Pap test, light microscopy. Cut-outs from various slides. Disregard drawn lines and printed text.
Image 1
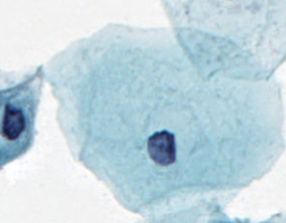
Interpretation: intermediate squamous cell(s).
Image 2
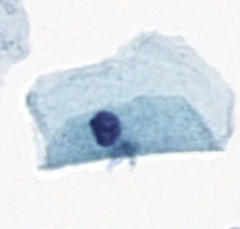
Read as intermediate squamous cell(s).
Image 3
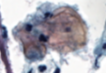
Superficial squamous cell(s).
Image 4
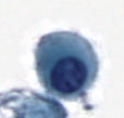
Seen here: atypical squamous cells, cannot exclude HSIL (ASC-H) (category: epithelial cell abnormality, squamous).
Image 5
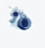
Read as parabasal cell(s).
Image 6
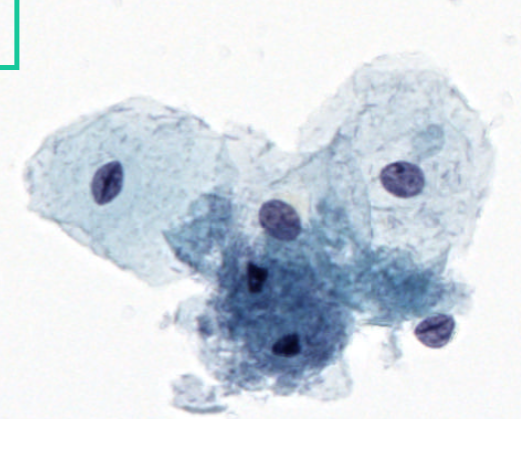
Intermediate squamous cell(s). Category: normal cellular component.